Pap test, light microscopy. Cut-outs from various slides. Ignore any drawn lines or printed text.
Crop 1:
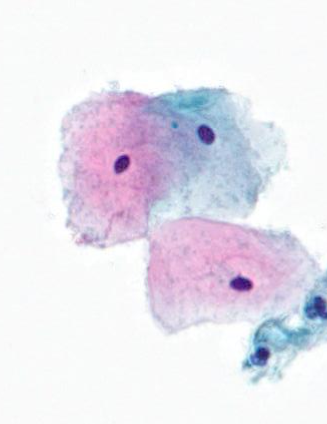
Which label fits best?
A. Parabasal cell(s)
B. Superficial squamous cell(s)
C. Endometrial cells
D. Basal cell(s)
B. Superficial squamous cell(s)
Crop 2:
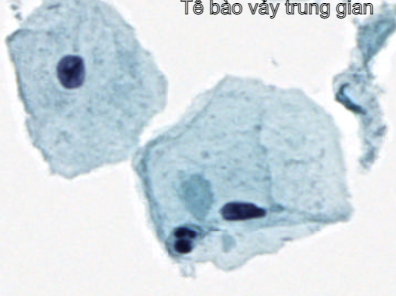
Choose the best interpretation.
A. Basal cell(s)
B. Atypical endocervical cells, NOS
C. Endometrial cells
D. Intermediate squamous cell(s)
D. Intermediate squamous cell(s)
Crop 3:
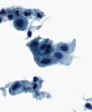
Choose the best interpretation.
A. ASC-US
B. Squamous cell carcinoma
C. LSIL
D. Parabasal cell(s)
D. Parabasal cell(s)